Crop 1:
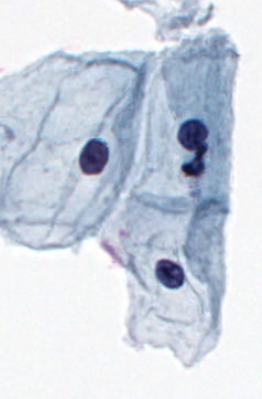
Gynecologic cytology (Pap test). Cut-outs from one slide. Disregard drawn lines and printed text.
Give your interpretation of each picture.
Intermediate squamous cell(s). Category: normal cellular component.
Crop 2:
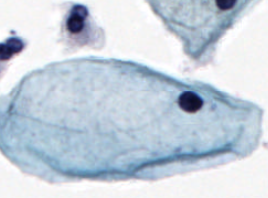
Superficial squamous cell(s).
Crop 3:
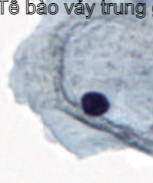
Read as superficial squamous cell(s).
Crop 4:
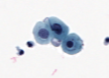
This shows parabasal cell(s).
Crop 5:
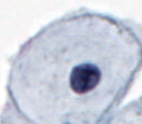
Read as intermediate squamous cell(s).